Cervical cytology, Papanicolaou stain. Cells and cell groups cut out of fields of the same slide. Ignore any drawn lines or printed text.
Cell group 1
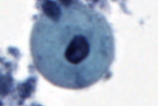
Parabasal cell(s).
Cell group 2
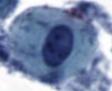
The finding here is parabasal cell(s).
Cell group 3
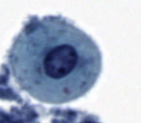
This shows parabasal cell(s).